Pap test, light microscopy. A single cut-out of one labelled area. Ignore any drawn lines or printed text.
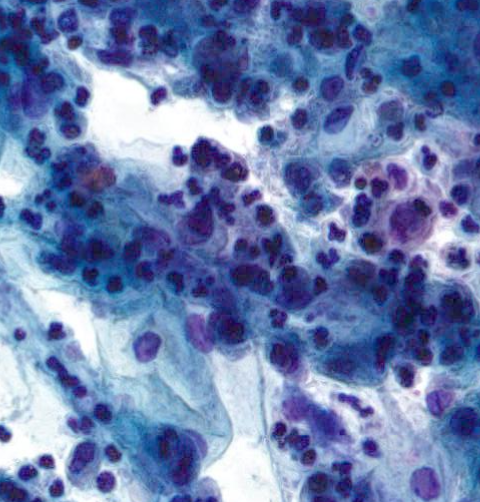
The finding here is high-grade squamous intraepithelial lesion (HSIL).